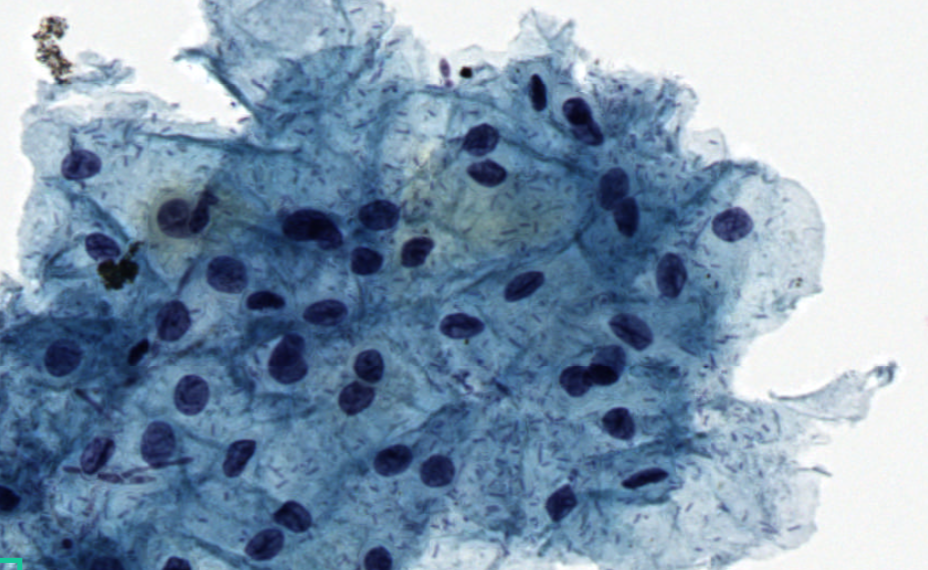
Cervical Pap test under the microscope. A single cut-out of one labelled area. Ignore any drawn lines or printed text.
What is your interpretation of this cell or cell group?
This shows intermediate squamous cell(s).